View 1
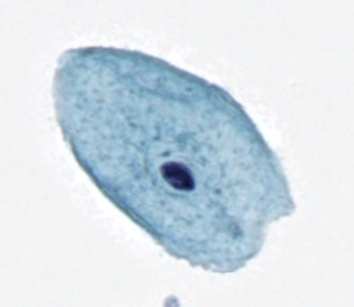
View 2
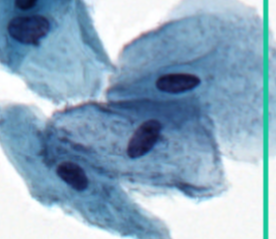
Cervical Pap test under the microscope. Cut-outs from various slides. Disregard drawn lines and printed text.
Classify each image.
View 1: intermediate squamous cell(s)
View 2: intermediate squamous cell(s)